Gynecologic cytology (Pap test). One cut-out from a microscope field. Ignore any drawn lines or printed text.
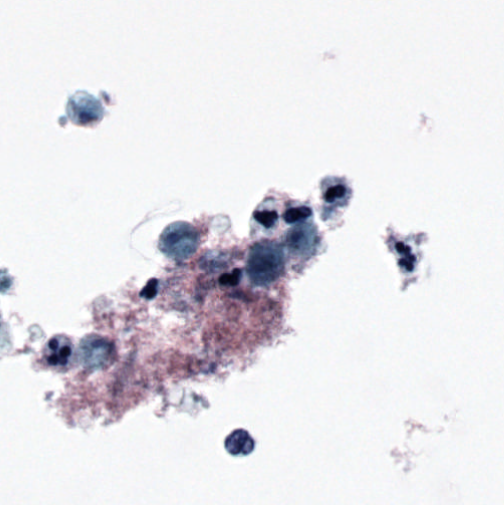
The finding here is Trichomonas vaginalis.